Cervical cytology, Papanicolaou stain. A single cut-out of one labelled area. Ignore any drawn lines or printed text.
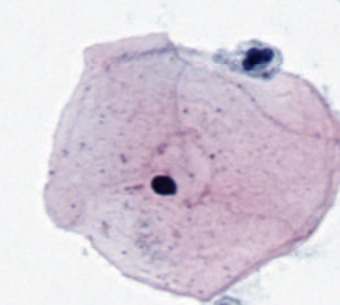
Interpretation: superficial squamous cell(s).